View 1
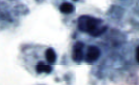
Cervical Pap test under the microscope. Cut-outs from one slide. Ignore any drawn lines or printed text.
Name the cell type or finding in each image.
This shows neutrophil(s).
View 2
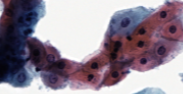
Interpretation: shift in flora suggestive of bacterial vaginosis.
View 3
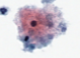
Shift in flora suggestive of bacterial vaginosis. Category: organism.
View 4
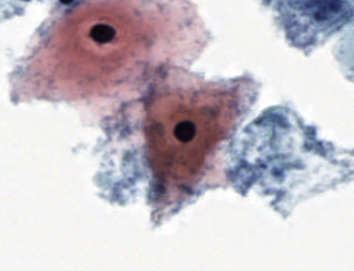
Shift in flora suggestive of bacterial vaginosis.
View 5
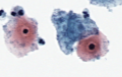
This shows shift in flora suggestive of bacterial vaginosis.